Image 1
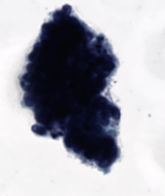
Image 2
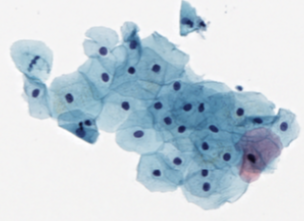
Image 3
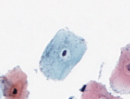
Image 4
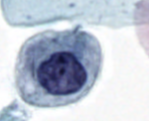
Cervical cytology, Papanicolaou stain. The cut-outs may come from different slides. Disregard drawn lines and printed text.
Image 1: adenocarcinoma in situ
Image 2: intermediate squamous cell(s)
Image 3: squamous cell(s) with a perinuclear halo
Image 4: LSIL